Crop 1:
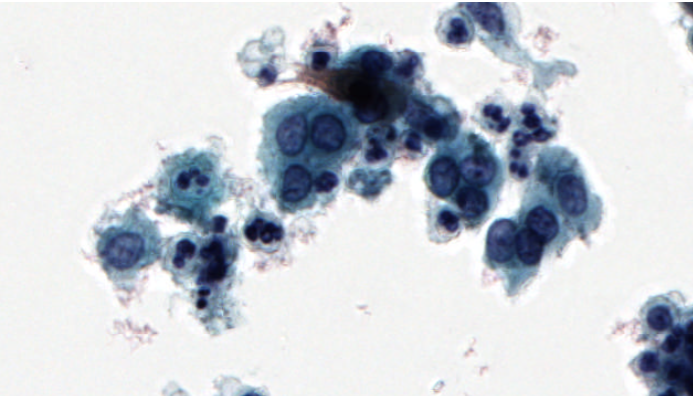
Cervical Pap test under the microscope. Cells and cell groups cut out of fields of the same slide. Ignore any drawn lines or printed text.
Finding: high-grade squamous intraepithelial lesion (HSIL)
Category: epithelial cell abnormality, squamous
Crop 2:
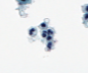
Finding: polymorphonuclear neutrophil(s)